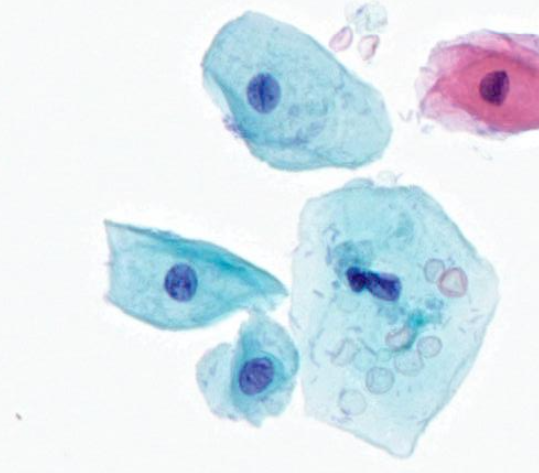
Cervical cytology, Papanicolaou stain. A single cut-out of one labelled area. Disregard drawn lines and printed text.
The finding here is intermediate squamous cell(s).